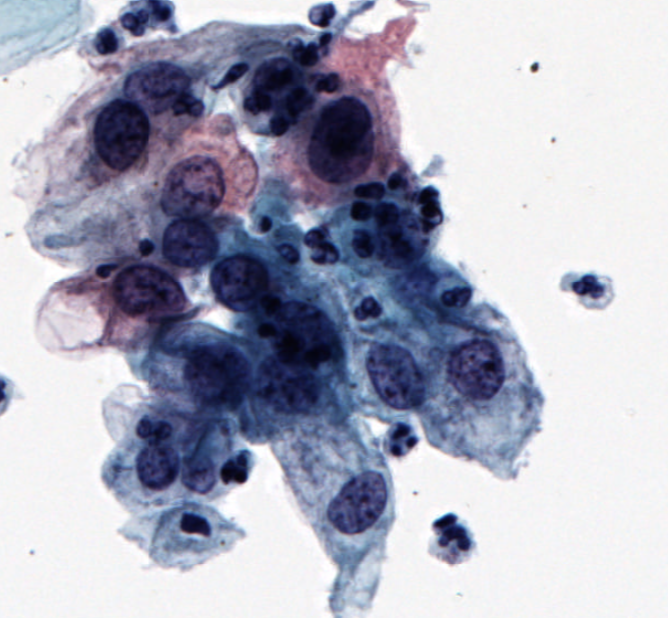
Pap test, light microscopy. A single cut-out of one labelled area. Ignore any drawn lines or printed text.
Interpretation: high-grade squamous intraepithelial lesion (HSIL).